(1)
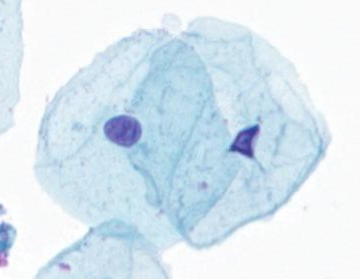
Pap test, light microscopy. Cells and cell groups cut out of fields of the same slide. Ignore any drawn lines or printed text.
Finding: intermediate squamous cell(s)
Category: normal cellular component
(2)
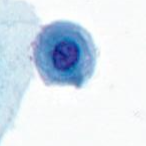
Finding: parabasal cell(s)
Category: normal cellular component